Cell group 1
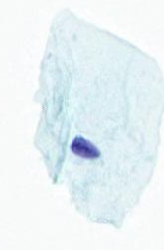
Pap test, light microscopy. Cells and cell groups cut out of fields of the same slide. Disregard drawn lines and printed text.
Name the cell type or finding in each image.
Seen here: superficial squamous cell(s) (category: normal cellular component).
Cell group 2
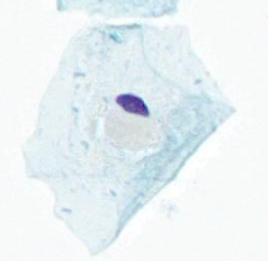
The finding here is superficial squamous cell(s).
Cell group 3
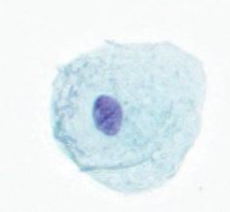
This shows intermediate squamous cell(s).
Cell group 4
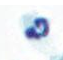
The finding here is neutrophil(s).
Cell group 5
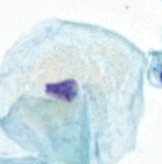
Seen here: superficial squamous cell(s) (category: normal cellular component).
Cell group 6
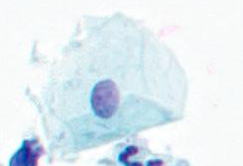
Read as intermediate squamous cell(s).